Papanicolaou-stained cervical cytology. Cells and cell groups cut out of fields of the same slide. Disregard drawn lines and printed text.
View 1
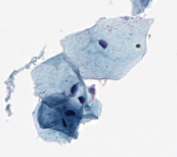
Read as intermediate squamous cell(s).
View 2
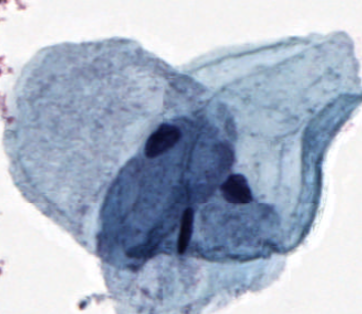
Interpretation: intermediate squamous cell(s).
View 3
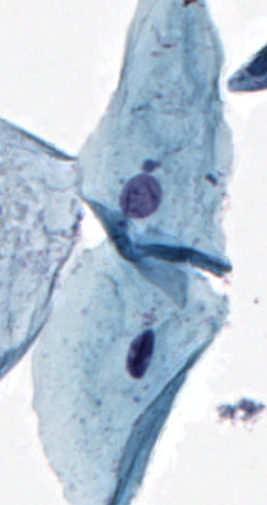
Seen here: intermediate squamous cell(s) (category: normal cellular component).
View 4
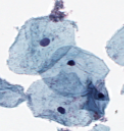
The finding here is intermediate squamous cell(s).
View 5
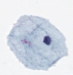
Intermediate squamous cell(s). Category: normal cellular component.
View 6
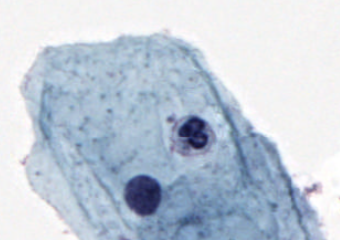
Seen here: intermediate squamous cell(s) (category: normal cellular component).